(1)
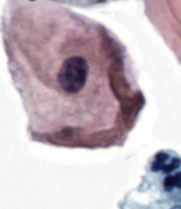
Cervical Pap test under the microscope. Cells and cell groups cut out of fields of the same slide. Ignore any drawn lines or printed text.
Finding: intermediate squamous cell(s)
Category: normal cellular component
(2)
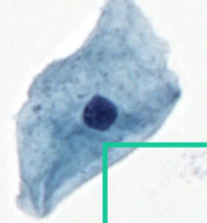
Finding: intermediate squamous cell(s)
Category: normal cellular component
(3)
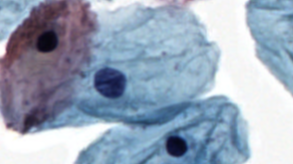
Finding: intermediate squamous cell(s)
Category: normal cellular component
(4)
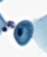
Finding: squamous metaplasia
Category: non-neoplastic finding
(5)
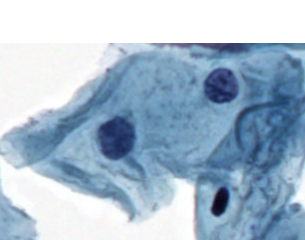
Finding: intermediate squamous cell(s)
Category: normal cellular component
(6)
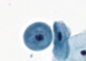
Finding: squamous metaplasia
Category: non-neoplastic finding